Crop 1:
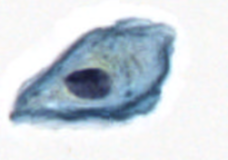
Pap test, light microscopy.
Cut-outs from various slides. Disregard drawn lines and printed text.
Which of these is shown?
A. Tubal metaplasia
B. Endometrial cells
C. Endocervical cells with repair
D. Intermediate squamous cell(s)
D. Intermediate squamous cell(s)
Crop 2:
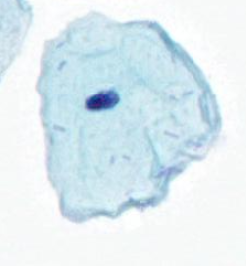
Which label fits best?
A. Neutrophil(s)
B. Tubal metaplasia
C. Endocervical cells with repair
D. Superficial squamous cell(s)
D. Superficial squamous cell(s)